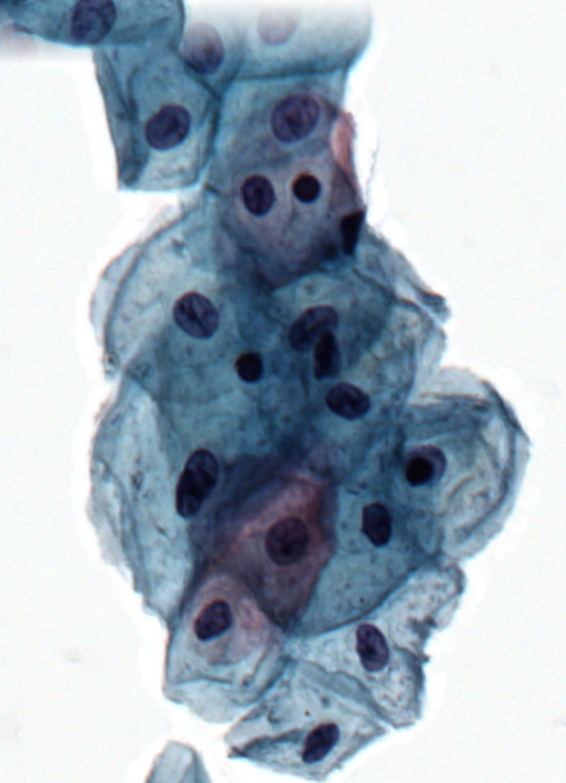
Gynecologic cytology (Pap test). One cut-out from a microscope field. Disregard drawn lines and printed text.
Intermediate squamous cell(s).